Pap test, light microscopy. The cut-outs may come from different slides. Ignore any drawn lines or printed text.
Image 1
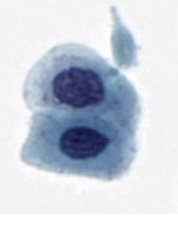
Atypical squamous cells, cannot exclude HSIL (ASC-H).
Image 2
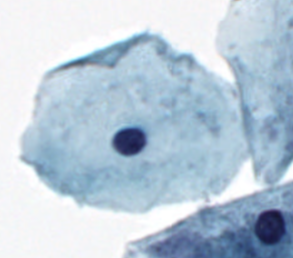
Superficial squamous cell(s).
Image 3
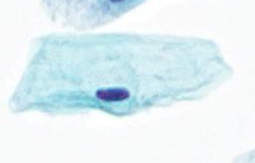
The finding here is atypical squamous cells of undetermined significance (ASC-US).
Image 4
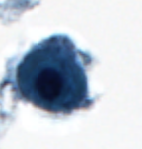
Seen here: parabasal cell(s) (category: normal cellular component).
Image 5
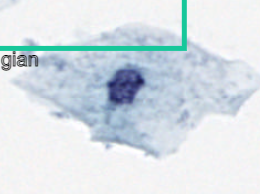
Read as intermediate squamous cell(s).
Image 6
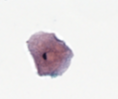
Seen here: superficial squamous cell(s) (category: normal cellular component).